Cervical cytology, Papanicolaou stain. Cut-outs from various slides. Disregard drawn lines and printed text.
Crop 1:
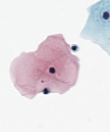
Seen here: superficial squamous cell(s) (category: normal cellular component).
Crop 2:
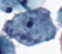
Seen here: shift in flora suggestive of bacterial vaginosis (category: organism).
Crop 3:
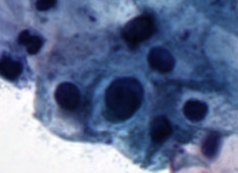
Atypical squamous cells of undetermined significance (ASC-US).
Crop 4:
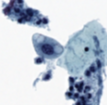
The finding here is squamous metaplasia.
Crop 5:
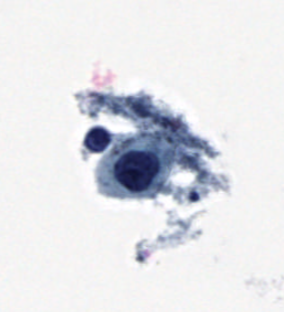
The finding here is atypical squamous cells of undetermined significance (ASC-US).
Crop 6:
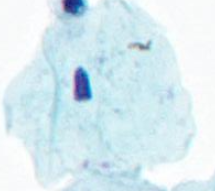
The finding here is superficial squamous cell(s).